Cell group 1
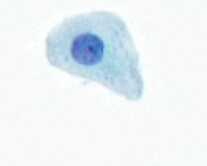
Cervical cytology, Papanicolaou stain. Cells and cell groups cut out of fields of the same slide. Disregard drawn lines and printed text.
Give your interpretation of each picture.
Read as squamous metaplasia.
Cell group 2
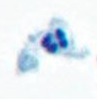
The finding here is polymorphonuclear neutrophil(s).
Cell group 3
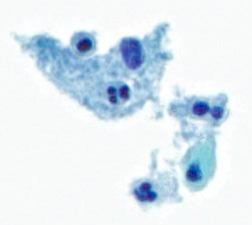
This shows polymorphonuclear neutrophil(s).
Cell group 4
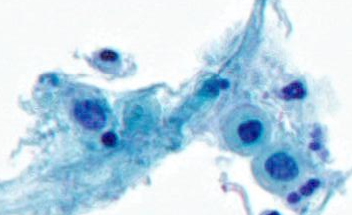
Interpretation: squamous metaplasia.
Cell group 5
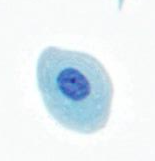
Interpretation: squamous metaplasia.
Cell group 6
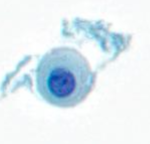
The finding here is parabasal cell(s).